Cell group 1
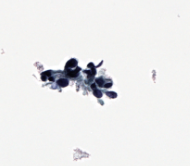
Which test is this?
Cervical Pap test under the microscope.
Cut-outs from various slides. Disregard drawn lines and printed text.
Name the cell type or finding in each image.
Read as high-grade squamous intraepithelial lesion (HSIL).
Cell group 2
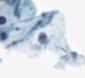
Interpretation: Trichomonas vaginalis.
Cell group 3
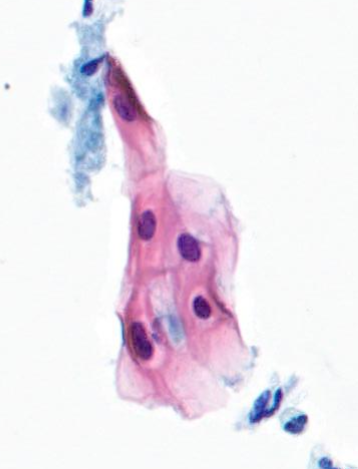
Read as ASC-US.
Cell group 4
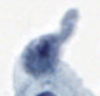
The finding here is Trichomonas vaginalis.
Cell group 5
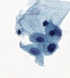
Squamous metaplasia.
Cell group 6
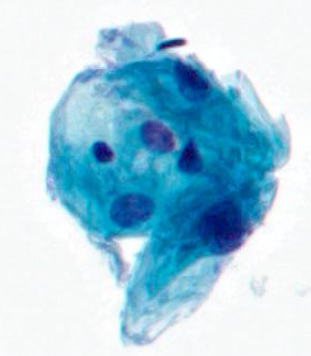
Squamous metaplasia.